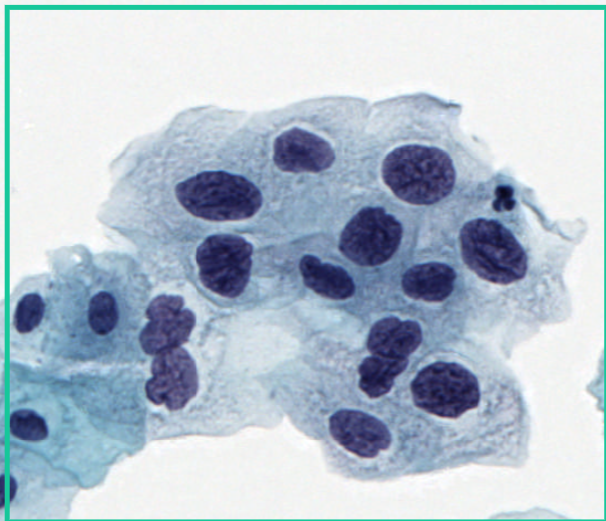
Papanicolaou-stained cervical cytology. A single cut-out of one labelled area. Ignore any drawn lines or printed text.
Finding: low-grade squamous intraepithelial lesion (LSIL)
Category: epithelial cell abnormality, squamous